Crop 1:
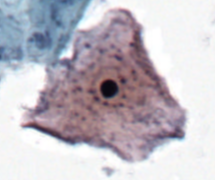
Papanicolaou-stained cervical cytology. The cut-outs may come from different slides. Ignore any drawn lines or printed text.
Superficial squamous cell(s). Category: normal cellular component.
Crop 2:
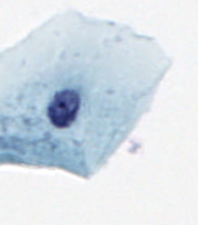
Intermediate squamous cell(s). Category: normal cellular component.